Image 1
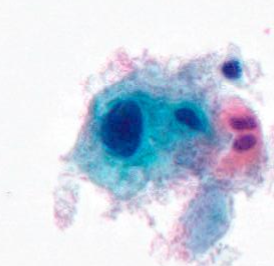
Papanicolaou-stained cervical cytology.
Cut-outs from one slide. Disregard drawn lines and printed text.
Finding: squamous cell carcinoma
Category: epithelial cell abnormality, squamous
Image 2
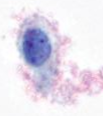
Finding: high-grade squamous intraepithelial lesion (HSIL)
Category: epithelial cell abnormality, squamous